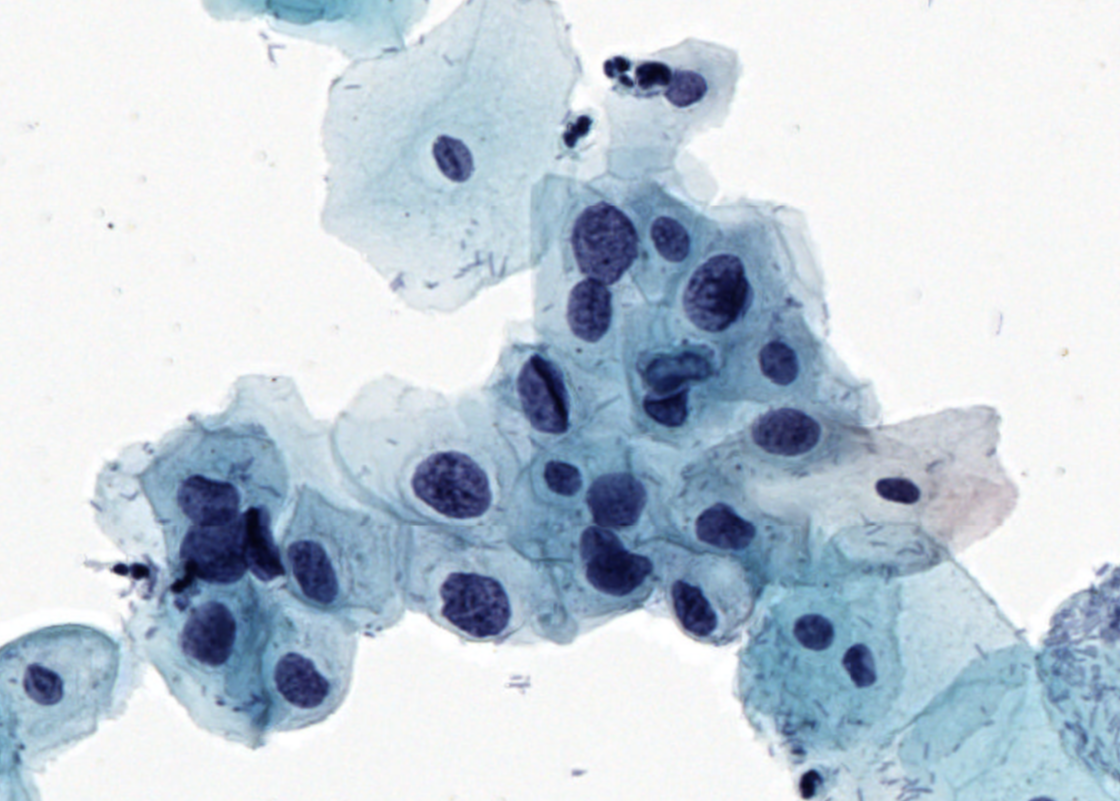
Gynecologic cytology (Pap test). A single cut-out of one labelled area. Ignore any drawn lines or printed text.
The finding here is low-grade squamous intraepithelial lesion (LSIL).